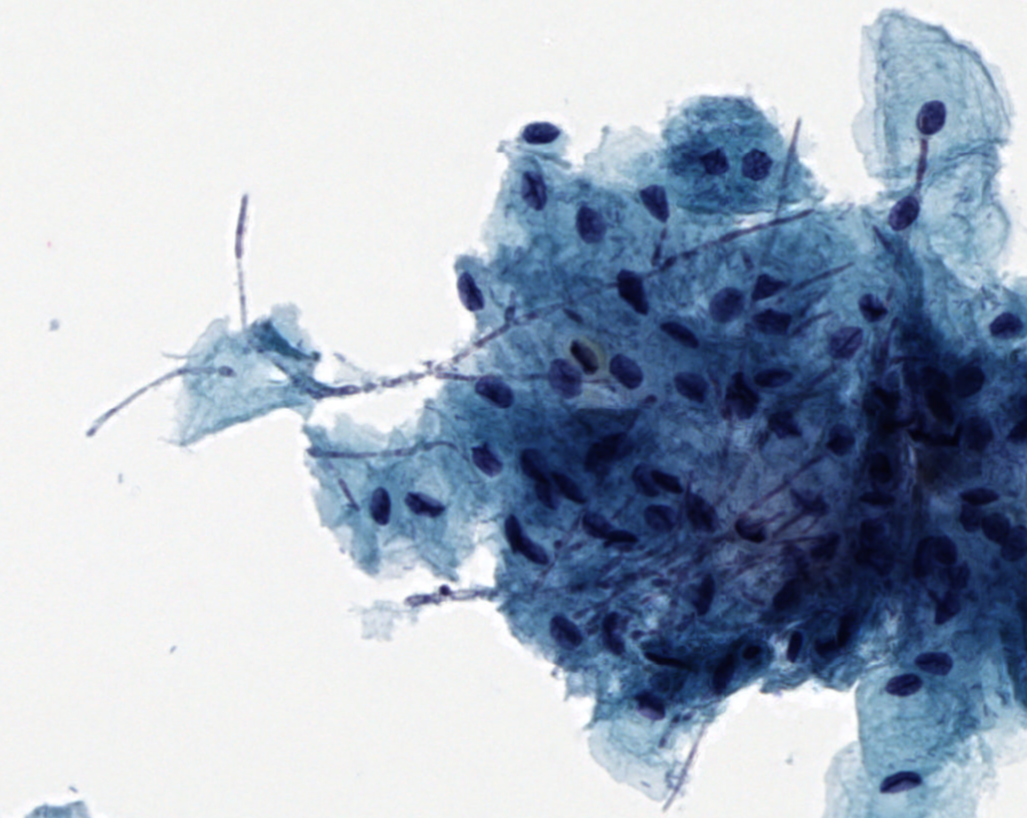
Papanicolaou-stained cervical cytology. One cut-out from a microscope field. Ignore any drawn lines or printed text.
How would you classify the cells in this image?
Fungal organisms morphologically consistent with Candida spp. Category: organism.